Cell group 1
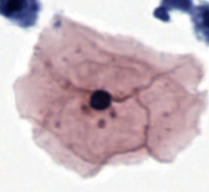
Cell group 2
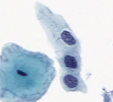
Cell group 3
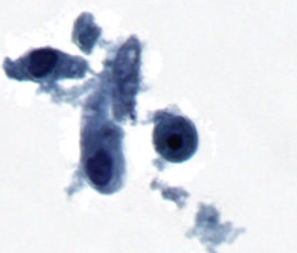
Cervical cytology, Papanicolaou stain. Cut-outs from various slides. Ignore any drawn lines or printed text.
Cell group 1: superficial squamous cell(s)
Cell group 2: atypical squamous cells, cannot exclude HSIL (ASC-H)
Cell group 3: parabasal cell(s)